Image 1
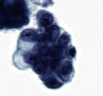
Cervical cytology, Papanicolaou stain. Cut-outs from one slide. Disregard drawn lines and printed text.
Finding: endometrial cells
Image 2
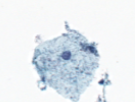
Finding: Gardnerella vaginalis (shift in flora suggestive of bacterial vaginosis)
Category: organism
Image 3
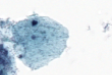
Finding: Gardnerella vaginalis (shift in flora suggestive of bacterial vaginosis)
Category: organism
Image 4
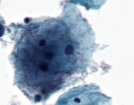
Finding: Gardnerella vaginalis (shift in flora suggestive of bacterial vaginosis)
Category: organism
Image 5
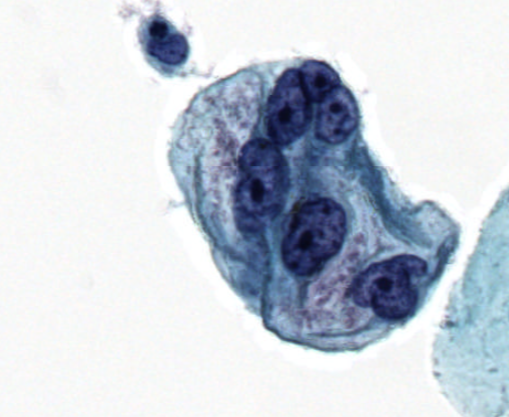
Finding: atypical endocervical cells, favor neoplastic
Category: epithelial cell abnormality, glandular
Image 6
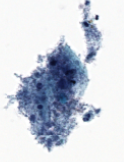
Finding: Gardnerella vaginalis (shift in flora suggestive of bacterial vaginosis)
Category: organism